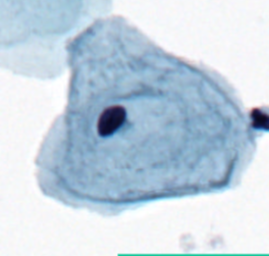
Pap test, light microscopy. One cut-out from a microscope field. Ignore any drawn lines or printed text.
{"finding": "superficial squamous cell(s)", "category": "normal cellular component"}